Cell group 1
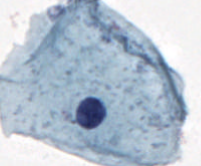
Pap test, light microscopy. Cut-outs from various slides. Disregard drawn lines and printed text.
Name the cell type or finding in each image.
The finding here is intermediate squamous cell(s).
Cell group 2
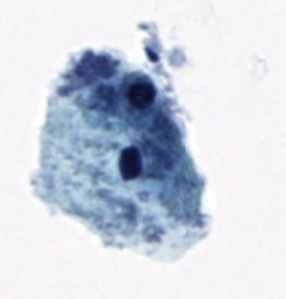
Gardnerella vaginalis (shift in flora suggestive of bacterial vaginosis).
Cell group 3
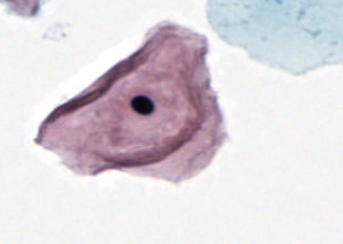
Read as superficial squamous cell(s).
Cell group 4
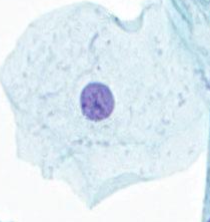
Intermediate squamous cell(s). Category: normal cellular component.
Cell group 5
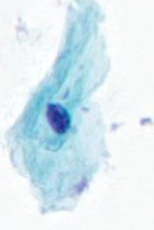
Interpretation: intermediate squamous cell(s).